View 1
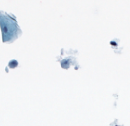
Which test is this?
Gynecologic cytology (Pap test).
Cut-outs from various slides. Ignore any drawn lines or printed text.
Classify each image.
The finding here is Trichomonas vaginalis.
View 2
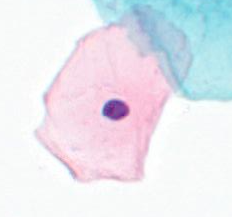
Seen here: superficial squamous cell(s) (category: normal cellular component).
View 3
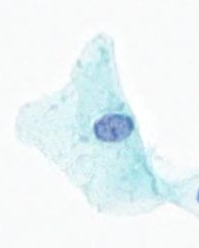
The finding here is intermediate squamous cell(s).
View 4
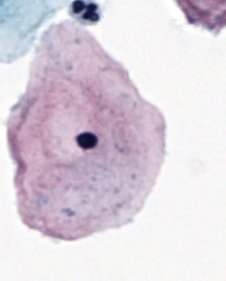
Superficial squamous cell(s).
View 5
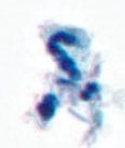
Read as neutrophil(s).
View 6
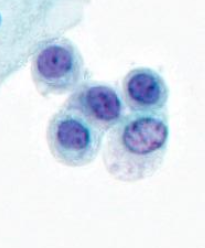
Interpretation: HSIL.